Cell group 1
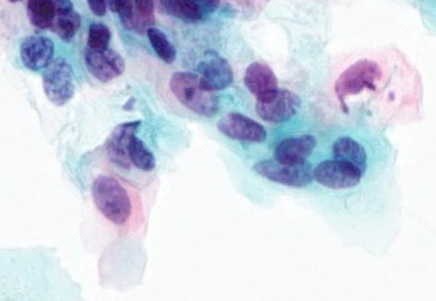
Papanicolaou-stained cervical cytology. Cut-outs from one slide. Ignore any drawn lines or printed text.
HSIL. Category: epithelial cell abnormality, squamous.
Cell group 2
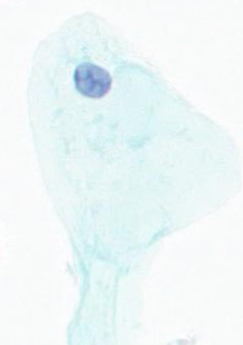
Read as intermediate squamous cell(s).
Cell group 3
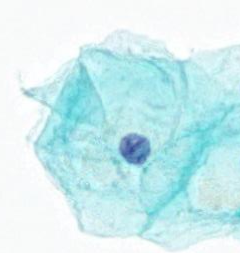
Interpretation: intermediate squamous cell(s).
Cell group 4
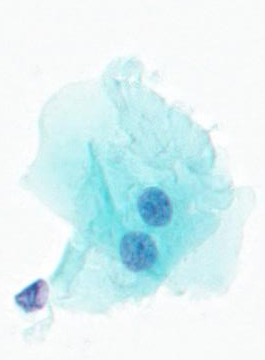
Intermediate squamous cell(s).
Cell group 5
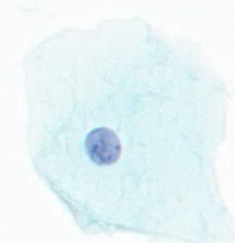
Intermediate squamous cell(s).
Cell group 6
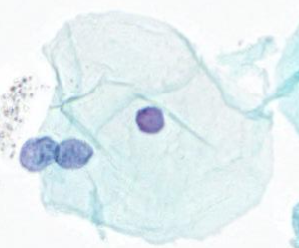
Interpretation: superficial squamous cell(s).